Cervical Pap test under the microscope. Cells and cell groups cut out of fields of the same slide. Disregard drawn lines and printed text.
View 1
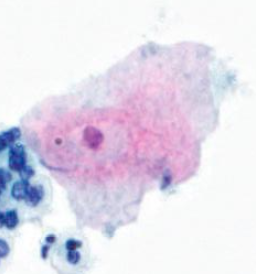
Superficial squamous cell(s).
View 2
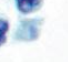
This shows Trichomonas vaginalis.
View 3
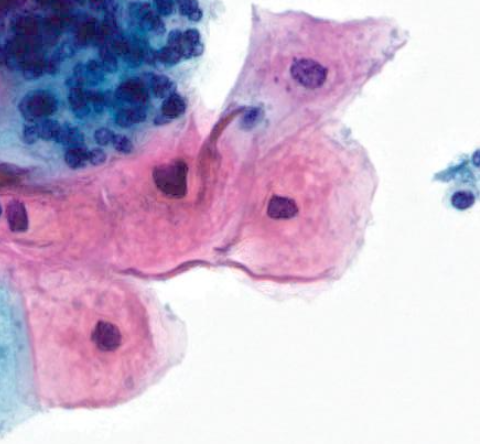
Interpretation: superficial squamous cell(s).
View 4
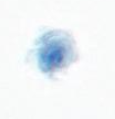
The finding here is Trichomonas vaginalis.
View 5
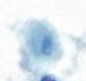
Seen here: Trichomonas vaginalis (category: organism).
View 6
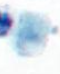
Read as Trichomonas vaginalis.
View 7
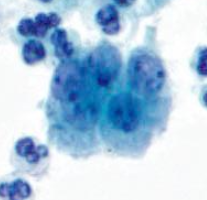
Read as squamous metaplasia.
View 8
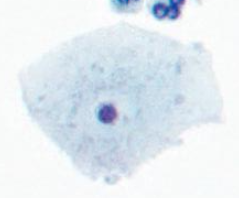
The finding here is superficial squamous cell(s).